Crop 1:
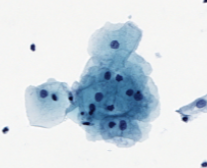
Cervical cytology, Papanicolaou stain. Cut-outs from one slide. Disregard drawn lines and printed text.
Intermediate squamous cell(s).
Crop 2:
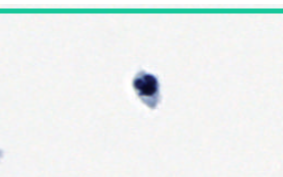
This shows neutrophil(s).
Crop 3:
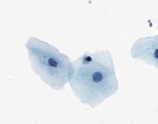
Read as intermediate squamous cell(s).
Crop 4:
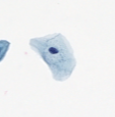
Interpretation: intermediate squamous cell(s).
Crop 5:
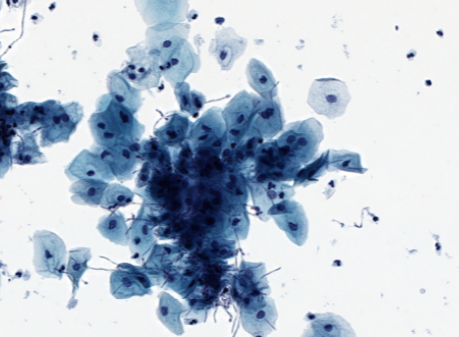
Candida spp.